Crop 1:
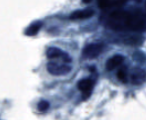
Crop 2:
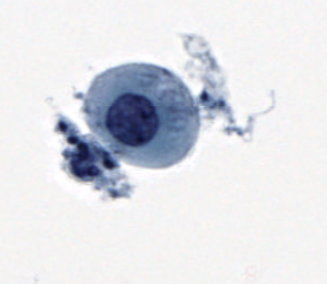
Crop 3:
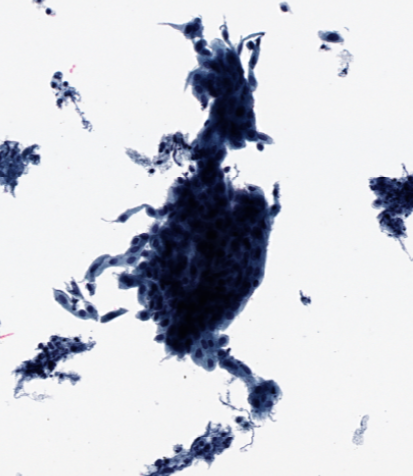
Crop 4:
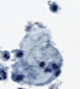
Gynecologic cytology (Pap test).
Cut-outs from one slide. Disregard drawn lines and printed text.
Crop 1: neutrophil(s)
Crop 2: squamous metaplasia
Crop 3: parabasal cell(s)
Crop 4: Gardnerella vaginalis